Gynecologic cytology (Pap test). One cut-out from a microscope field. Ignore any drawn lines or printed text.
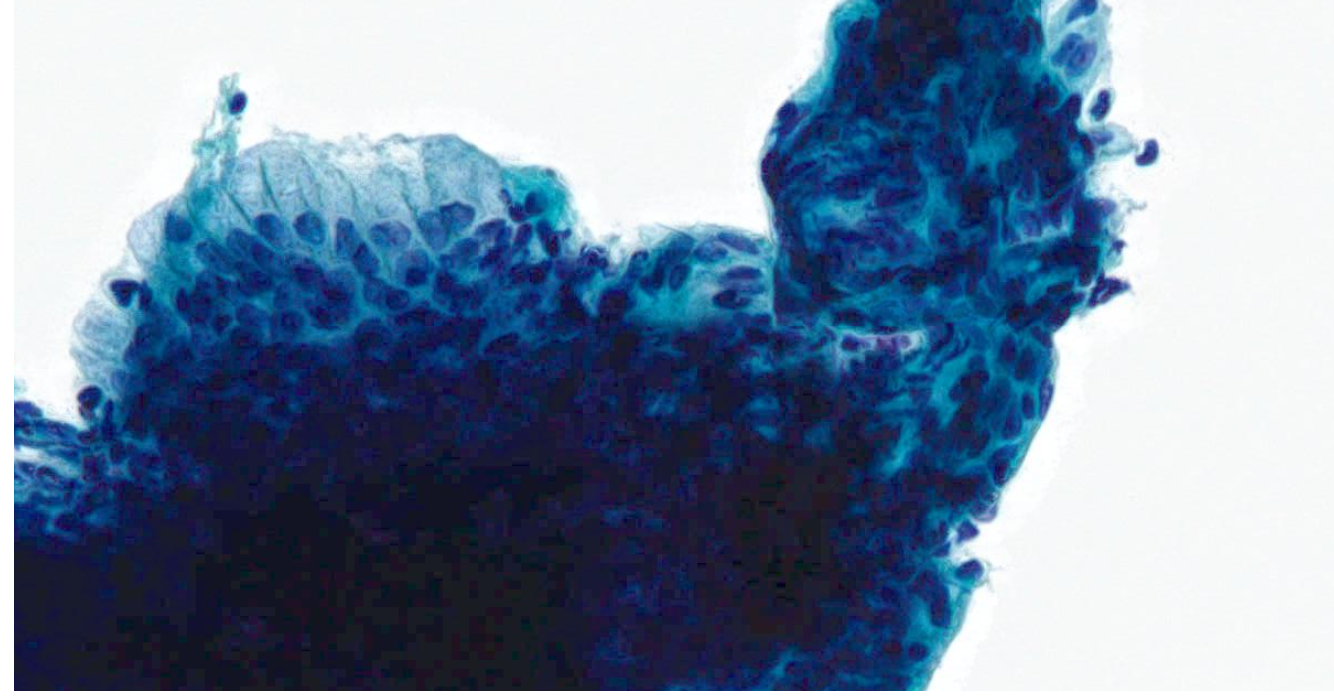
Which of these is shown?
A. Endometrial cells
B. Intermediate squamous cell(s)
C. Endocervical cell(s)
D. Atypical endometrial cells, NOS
C. Endocervical cell(s)